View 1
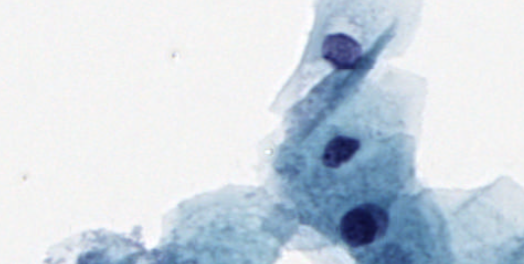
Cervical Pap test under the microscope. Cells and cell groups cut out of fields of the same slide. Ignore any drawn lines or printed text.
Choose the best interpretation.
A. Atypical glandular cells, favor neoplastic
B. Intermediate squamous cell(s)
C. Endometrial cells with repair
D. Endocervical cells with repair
B. Intermediate squamous cell(s)
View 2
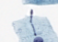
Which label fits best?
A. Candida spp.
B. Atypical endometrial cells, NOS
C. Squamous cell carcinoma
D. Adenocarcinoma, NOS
A. Candida spp.